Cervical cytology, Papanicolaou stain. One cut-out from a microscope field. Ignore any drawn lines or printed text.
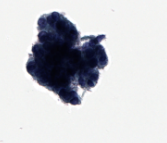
Seen here: high-grade squamous intraepithelial lesion (HSIL) (category: epithelial cell abnormality, squamous).